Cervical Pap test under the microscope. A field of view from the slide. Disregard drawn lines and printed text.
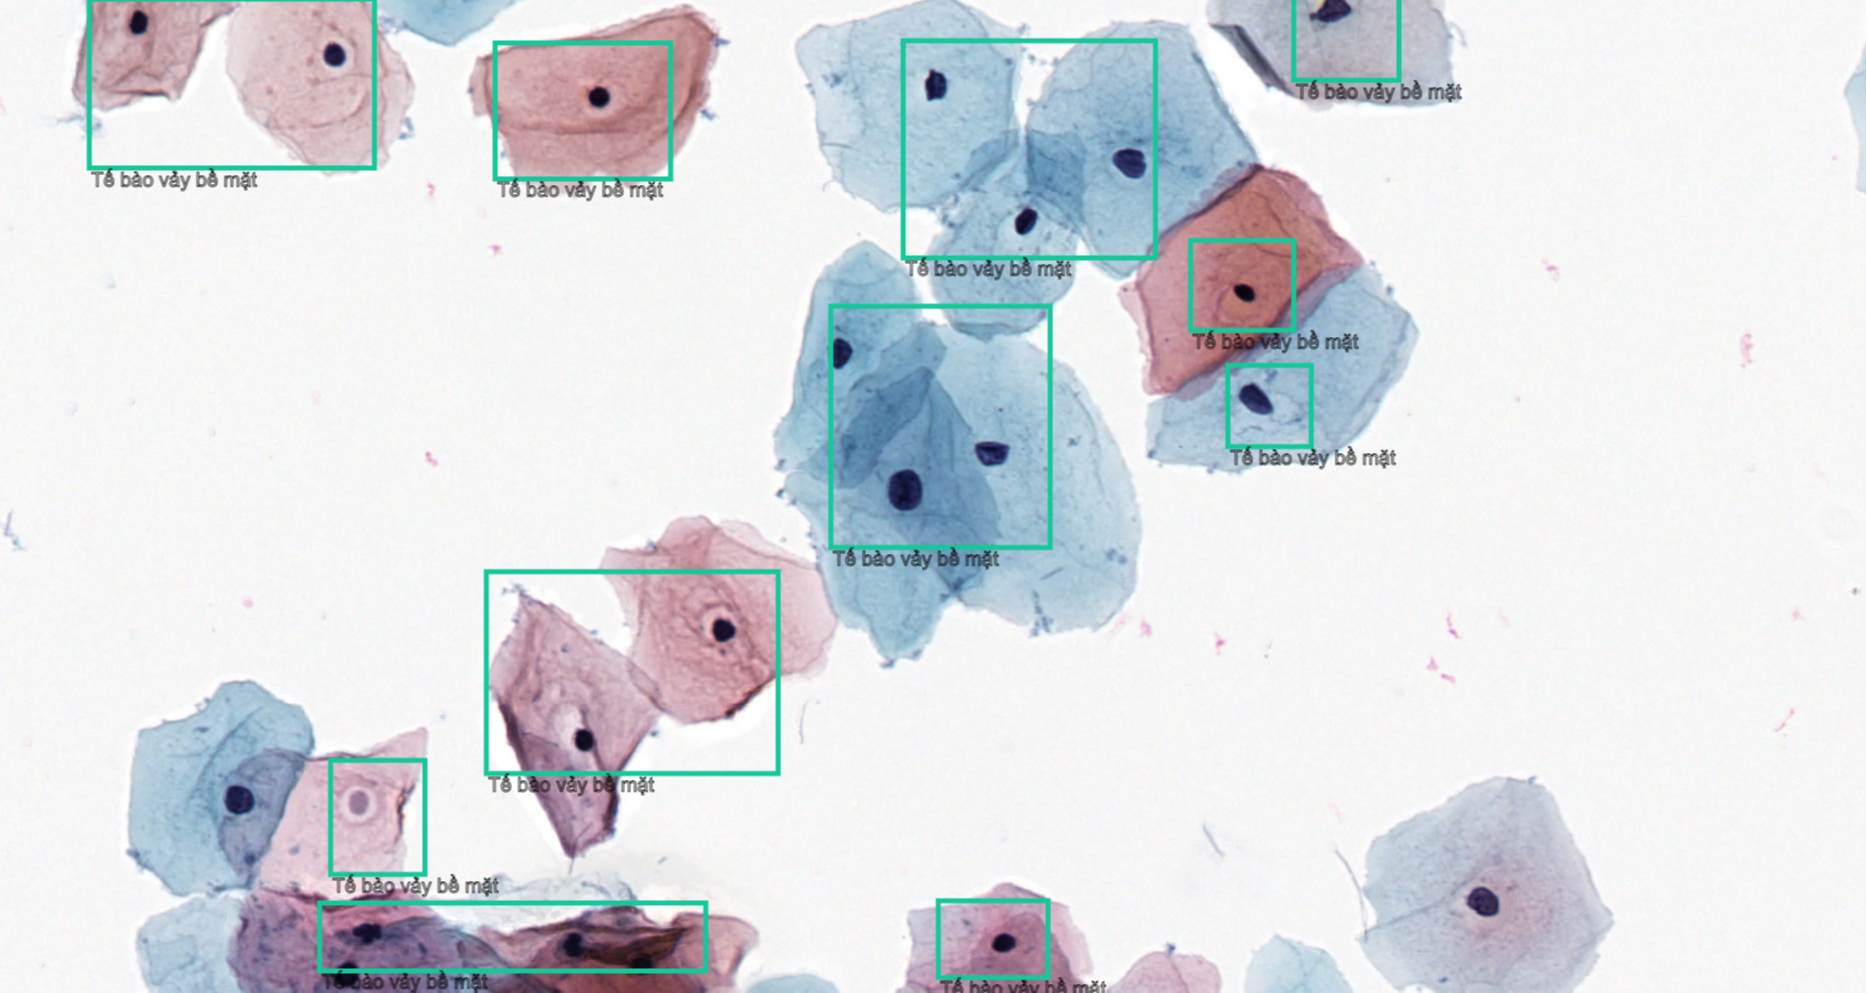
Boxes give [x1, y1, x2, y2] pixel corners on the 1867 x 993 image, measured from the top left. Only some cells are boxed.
- [123, 697, 346, 921]: intermediate squamous cell(s)
- [452, 17, 735, 221]: superficial squamous cell(s)
- [592, 502, 869, 715]: superficial squamous cell(s)
- [737, 252, 983, 493]: intermediate squamous cell(s)
- [781, 6, 1022, 219]: superficial squamous cell(s)
- [1134, 144, 1384, 414]: superficial squamous cell(s)
- [1327, 759, 1639, 987]: superficial squamous cell(s)